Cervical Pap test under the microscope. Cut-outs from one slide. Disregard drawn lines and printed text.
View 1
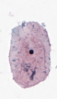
Superficial squamous cell(s).
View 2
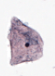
Superficial squamous cell(s). Category: normal cellular component.
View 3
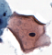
This shows superficial squamous cell(s).
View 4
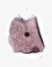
Superficial squamous cell(s).
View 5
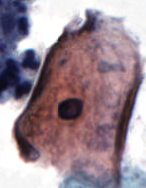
Seen here: superficial squamous cell(s) (category: normal cellular component).